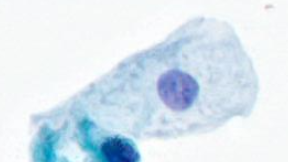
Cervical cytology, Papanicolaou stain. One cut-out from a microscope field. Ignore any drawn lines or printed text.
{"finding": "intermediate squamous cell(s)", "category": "normal cellular component"}